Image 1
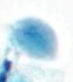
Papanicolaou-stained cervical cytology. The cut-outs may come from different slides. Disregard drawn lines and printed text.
{"finding": "Trichomonas vaginalis", "category": "organism"}
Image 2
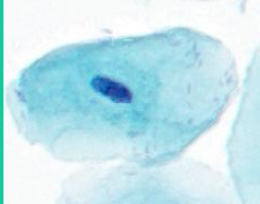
{"finding": "superficial squamous cell(s)", "category": "normal cellular component"}
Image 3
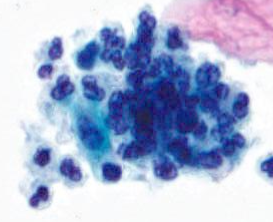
{"finding": "neutrophil(s)"}